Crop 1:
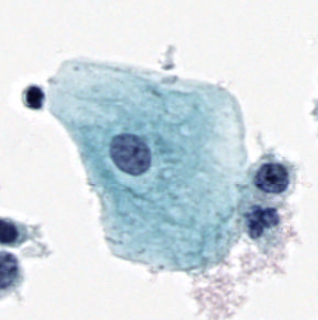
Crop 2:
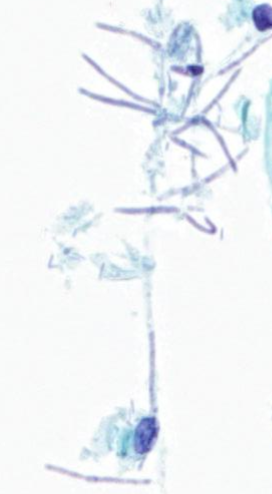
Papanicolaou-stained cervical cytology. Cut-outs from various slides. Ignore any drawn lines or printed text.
Crop 1: intermediate squamous cell(s)
Crop 2: fungal organisms morphologically consistent with Candida spp.